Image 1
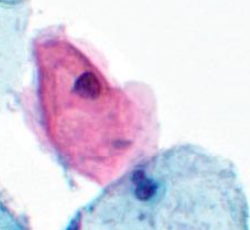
Cervical Pap test under the microscope.
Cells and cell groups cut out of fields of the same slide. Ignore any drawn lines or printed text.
Seen here: superficial squamous cell(s) (category: normal cellular component).
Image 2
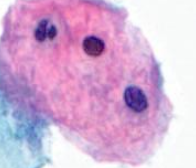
Seen here: superficial squamous cell(s) (category: normal cellular component).
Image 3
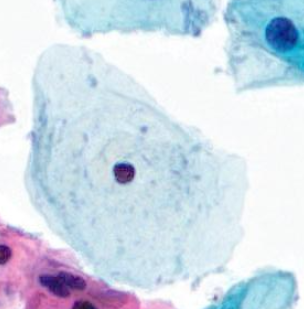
Read as superficial squamous cell(s).
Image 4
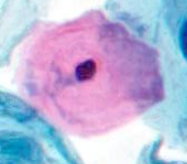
The finding here is superficial squamous cell(s).
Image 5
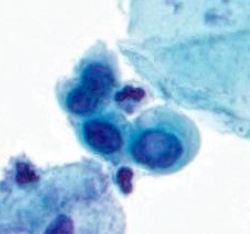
Interpretation: high-grade squamous intraepithelial lesion (HSIL).